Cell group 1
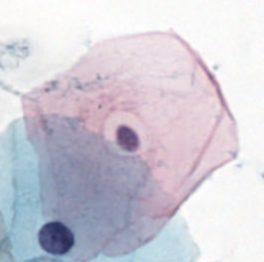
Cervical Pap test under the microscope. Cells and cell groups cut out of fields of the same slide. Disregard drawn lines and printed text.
Interpretation: superficial squamous cell(s).
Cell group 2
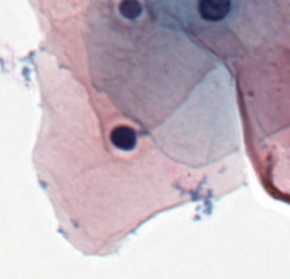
The finding here is superficial squamous cell(s).